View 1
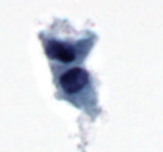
Papanicolaou-stained cervical cytology.
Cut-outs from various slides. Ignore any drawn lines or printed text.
This shows high-grade squamous intraepithelial lesion (HSIL).
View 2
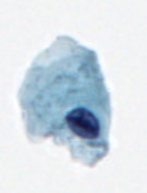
Read as intermediate squamous cell(s).
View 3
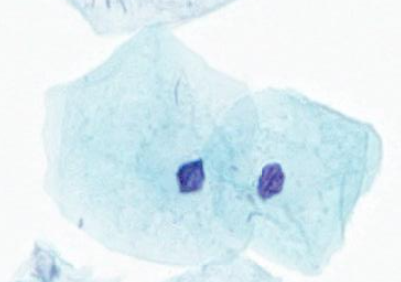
This shows superficial squamous cell(s).